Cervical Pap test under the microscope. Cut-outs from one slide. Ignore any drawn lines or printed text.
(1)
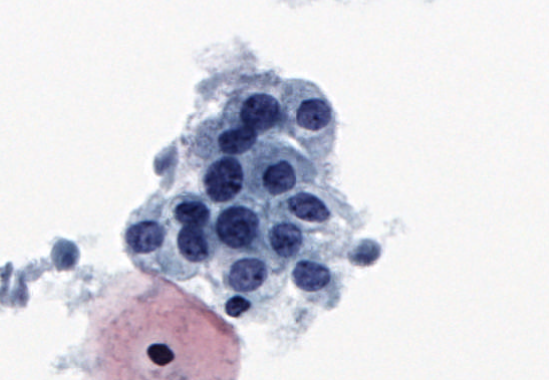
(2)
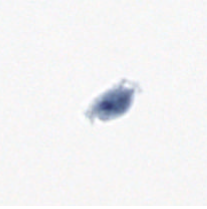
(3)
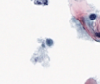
Image 1: endocervical glandular cell(s)
Image 2: Trichomonas vaginalis
Image 3: Trichomonas vaginalis